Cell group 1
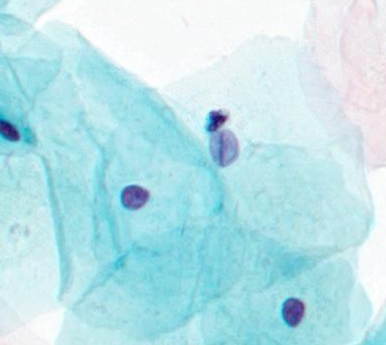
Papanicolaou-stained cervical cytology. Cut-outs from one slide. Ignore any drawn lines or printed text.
Interpretation: intermediate squamous cell(s).
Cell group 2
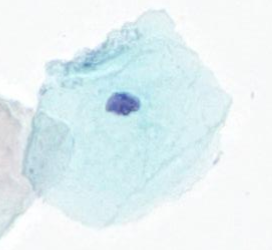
Intermediate squamous cell(s).
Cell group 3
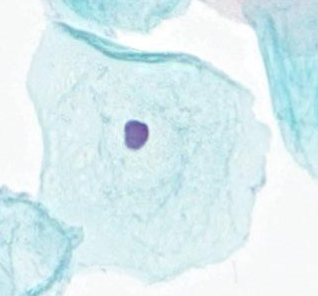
Interpretation: intermediate squamous cell(s).
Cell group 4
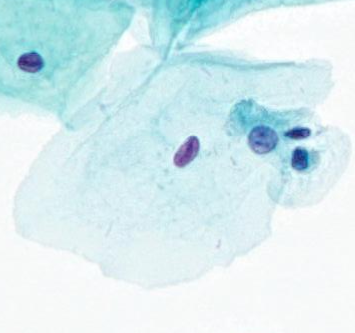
Read as superficial squamous cell(s).
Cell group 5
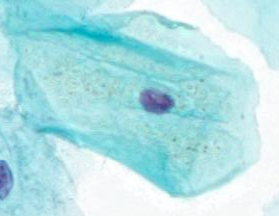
This shows intermediate squamous cell(s).
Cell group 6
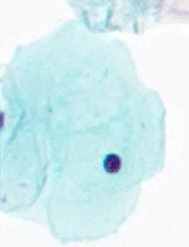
Seen here: superficial squamous cell(s) (category: normal cellular component).